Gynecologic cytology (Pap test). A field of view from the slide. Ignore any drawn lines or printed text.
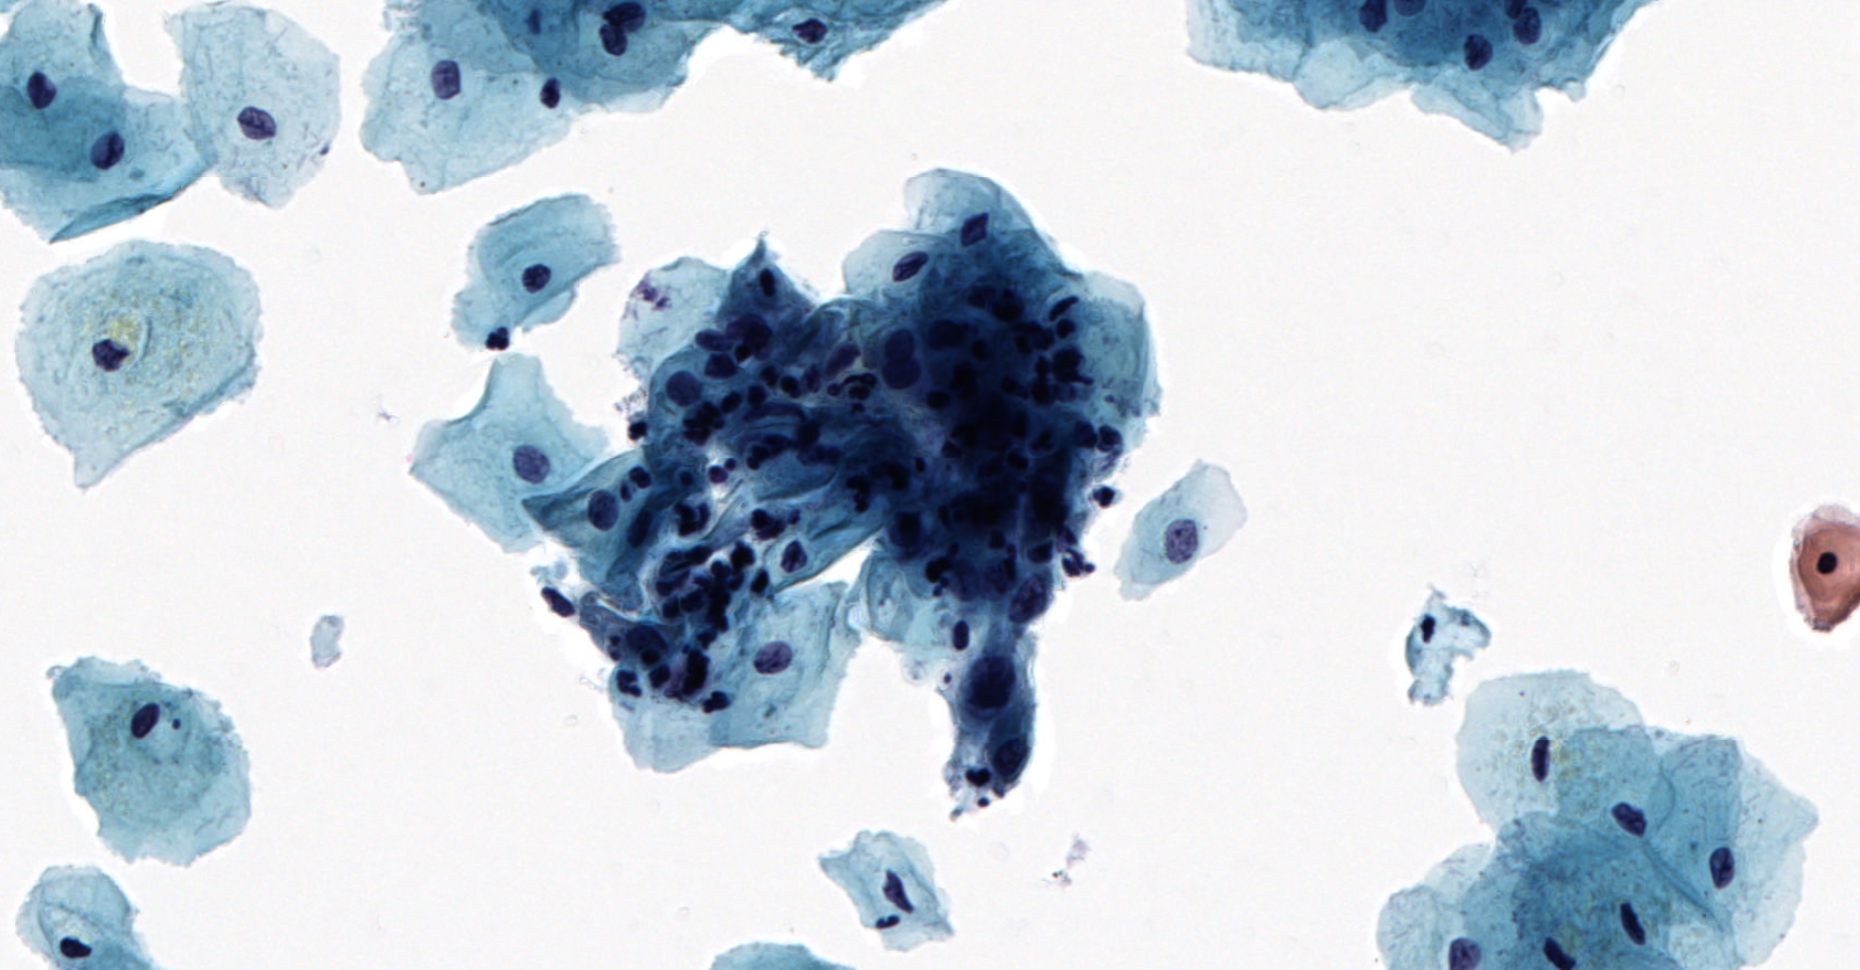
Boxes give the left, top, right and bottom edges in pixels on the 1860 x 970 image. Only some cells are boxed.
1. Intermediate squamous cell(s): left=0, top=0, right=422, bottom=272
2. Intermediate squamous cell(s): left=0, top=213, right=321, bottom=477
3. Intermediate squamous cell(s): left=0, top=602, right=295, bottom=873
4. Atypical squamous cells, cannot exclude HSIL (ASC-H): left=485, top=145, right=1222, bottom=869
5. Intermediate squamous cell(s): left=1077, top=449, right=1366, bottom=606